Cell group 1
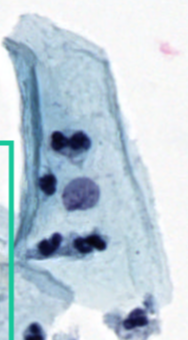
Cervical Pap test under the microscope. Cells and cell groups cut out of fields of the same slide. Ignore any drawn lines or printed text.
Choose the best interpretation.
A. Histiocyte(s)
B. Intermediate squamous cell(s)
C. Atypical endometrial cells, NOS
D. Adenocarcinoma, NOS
B. Intermediate squamous cell(s)
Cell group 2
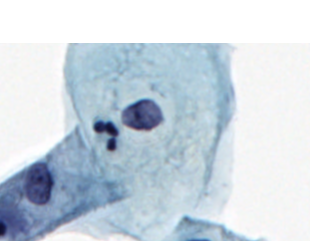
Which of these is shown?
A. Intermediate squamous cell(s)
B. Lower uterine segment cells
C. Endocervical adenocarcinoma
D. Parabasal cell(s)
A. Intermediate squamous cell(s)